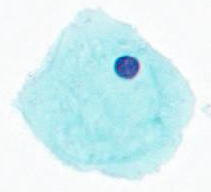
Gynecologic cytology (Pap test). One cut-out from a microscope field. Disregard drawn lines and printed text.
Finding: intermediate squamous cell(s)
Category: normal cellular component